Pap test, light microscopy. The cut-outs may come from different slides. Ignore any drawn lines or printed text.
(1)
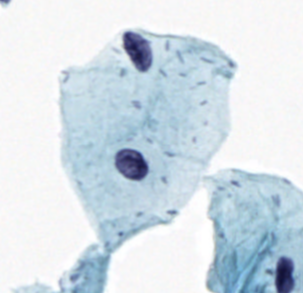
The finding here is intermediate squamous cell(s).
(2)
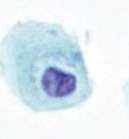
Interpretation: intermediate squamous cell(s).